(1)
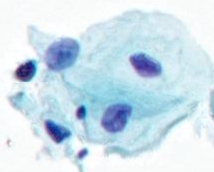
Papanicolaou-stained cervical cytology.
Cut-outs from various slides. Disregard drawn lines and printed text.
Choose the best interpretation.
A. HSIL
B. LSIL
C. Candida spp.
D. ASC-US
D. ASC-US
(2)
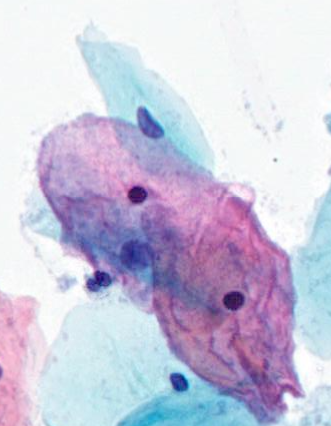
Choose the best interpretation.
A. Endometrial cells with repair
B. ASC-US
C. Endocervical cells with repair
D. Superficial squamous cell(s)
D. Superficial squamous cell(s)
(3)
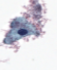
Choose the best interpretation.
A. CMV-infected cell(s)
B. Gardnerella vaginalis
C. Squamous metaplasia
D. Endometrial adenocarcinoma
C. Squamous metaplasia